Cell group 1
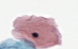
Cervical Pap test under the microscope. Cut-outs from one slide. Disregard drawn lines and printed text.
Finding: superficial squamous cell(s)
Category: normal cellular component
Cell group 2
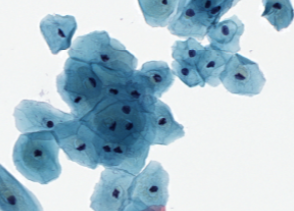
Finding: intermediate squamous cell(s)
Category: normal cellular component
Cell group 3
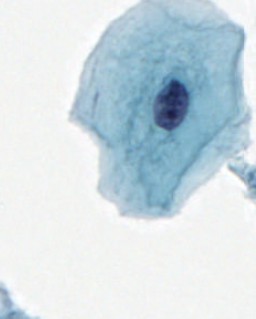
Finding: intermediate squamous cell(s)
Category: normal cellular component